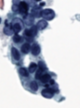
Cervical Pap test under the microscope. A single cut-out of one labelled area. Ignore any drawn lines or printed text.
Finding: endometrial cells